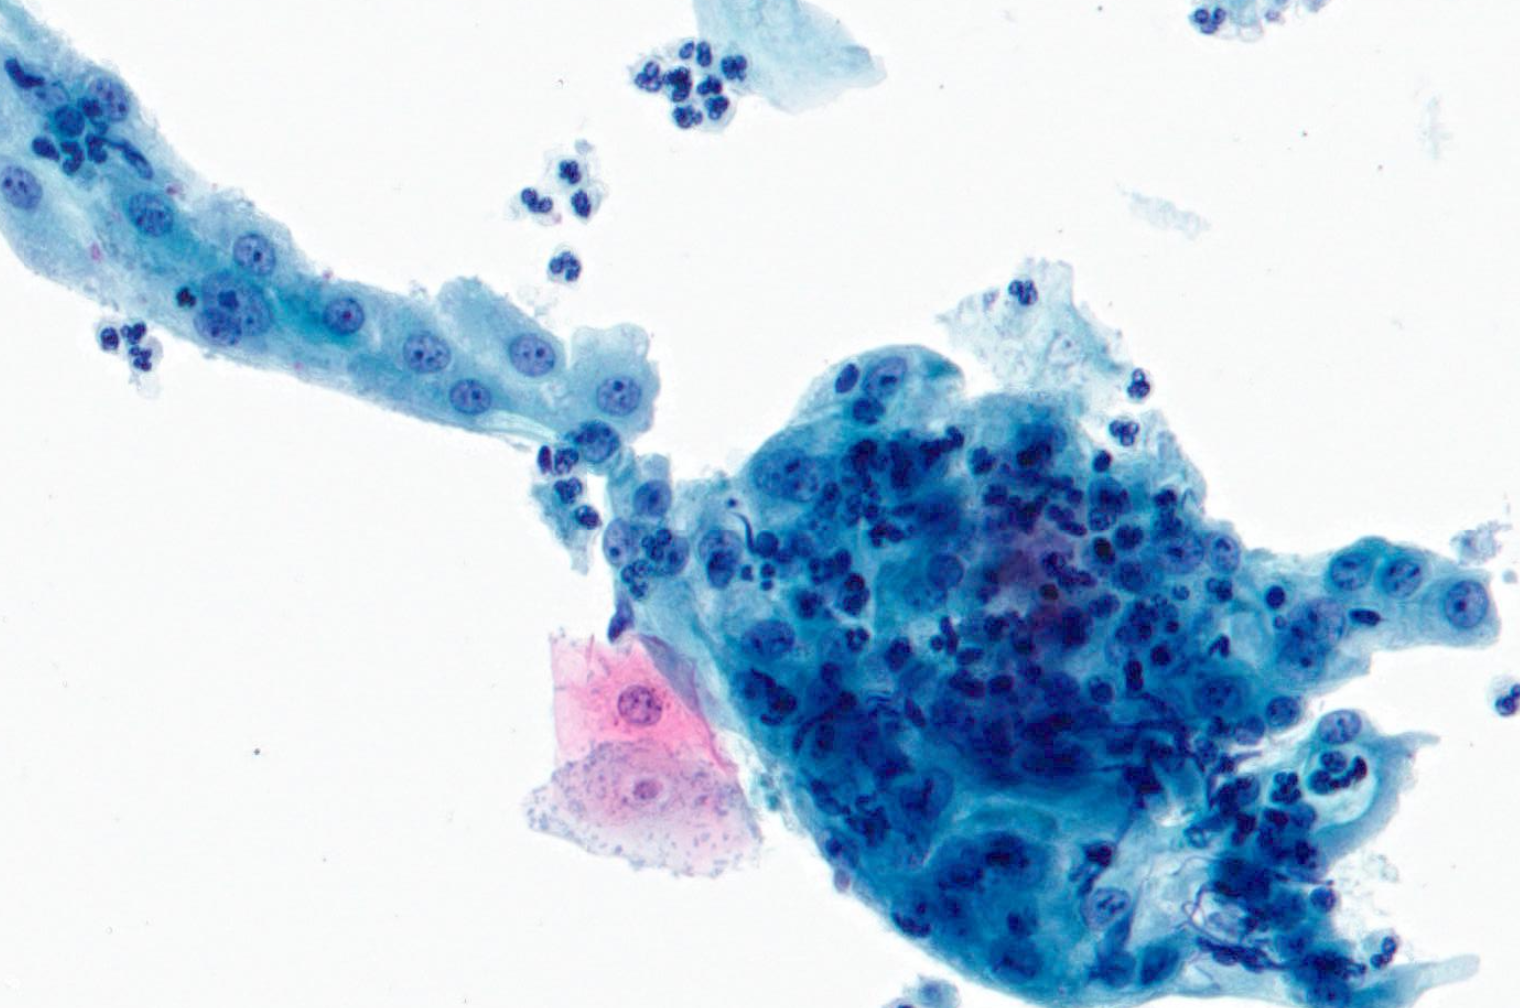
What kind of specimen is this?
Papanicolaou-stained cervical cytology.
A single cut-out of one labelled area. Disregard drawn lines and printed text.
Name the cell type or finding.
Seen here: squamous metaplasia (category: non-neoplastic finding).